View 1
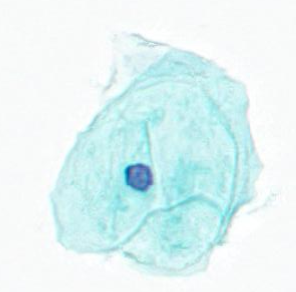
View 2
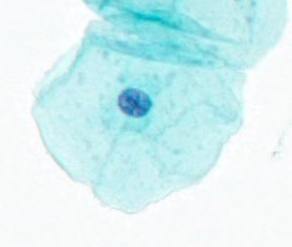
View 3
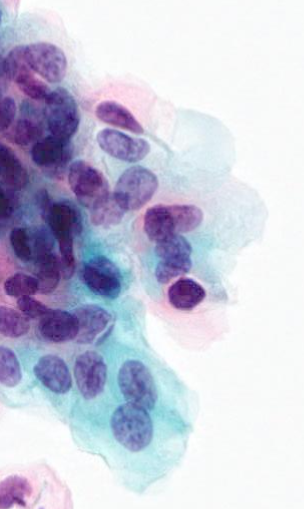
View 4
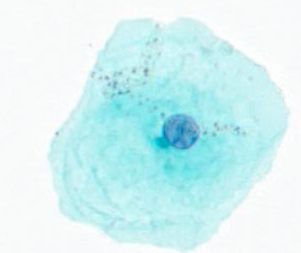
Pap test, light microscopy.
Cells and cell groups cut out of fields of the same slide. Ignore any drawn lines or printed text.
View 1: intermediate squamous cell(s)
View 2: intermediate squamous cell(s)
View 3: atypical squamous cells, cannot exclude HSIL (ASC-H)
View 4: intermediate squamous cell(s)